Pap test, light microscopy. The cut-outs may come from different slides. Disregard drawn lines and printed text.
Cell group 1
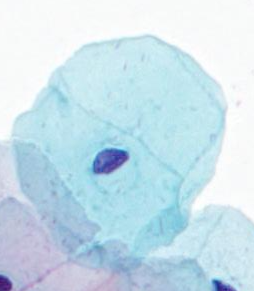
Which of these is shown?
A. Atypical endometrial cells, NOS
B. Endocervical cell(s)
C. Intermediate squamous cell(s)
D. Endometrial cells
C. Intermediate squamous cell(s)
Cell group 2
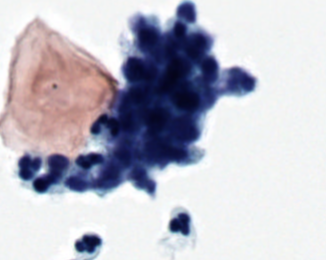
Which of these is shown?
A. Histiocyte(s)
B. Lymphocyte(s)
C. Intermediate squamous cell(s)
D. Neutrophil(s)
D. Neutrophil(s)
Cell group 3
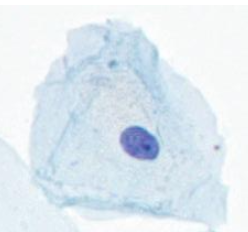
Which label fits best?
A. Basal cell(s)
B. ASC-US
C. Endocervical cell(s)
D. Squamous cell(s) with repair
B. ASC-US